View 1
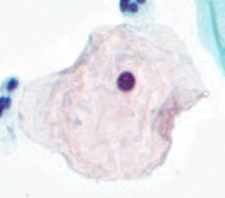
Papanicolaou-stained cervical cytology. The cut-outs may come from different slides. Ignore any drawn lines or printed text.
{"finding": "superficial squamous cell(s)", "category": "normal cellular component"}
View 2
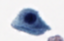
{"finding": "ASC-H", "category": "epithelial cell abnormality, squamous"}
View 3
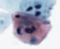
{"finding": "superficial squamous cell(s)", "category": "normal cellular component"}
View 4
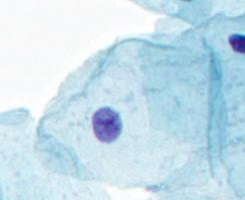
{"finding": "intermediate squamous cell(s)", "category": "normal cellular component"}
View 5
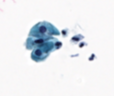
{"finding": "squamous metaplasia", "category": "non-neoplastic finding"}
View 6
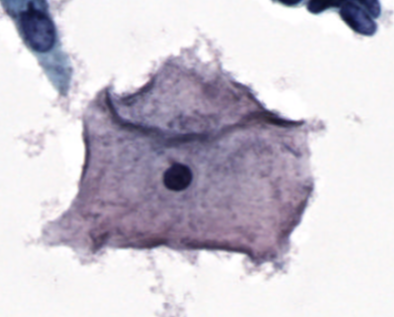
{"finding": "superficial squamous cell(s)", "category": "normal cellular component"}